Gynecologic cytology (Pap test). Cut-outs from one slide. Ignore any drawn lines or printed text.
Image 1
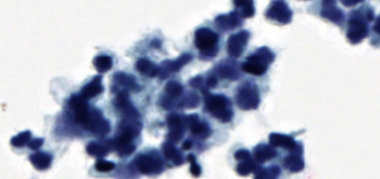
{"finding": "neutrophil(s)"}
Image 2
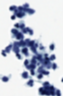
{"finding": "neutrophil(s)"}
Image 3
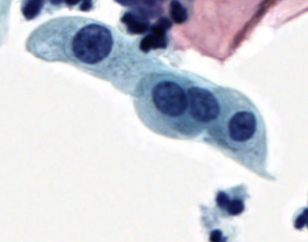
{"finding": "squamous metaplasia", "category": "non-neoplastic finding"}
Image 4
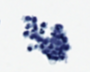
{"finding": "neutrophil(s)"}